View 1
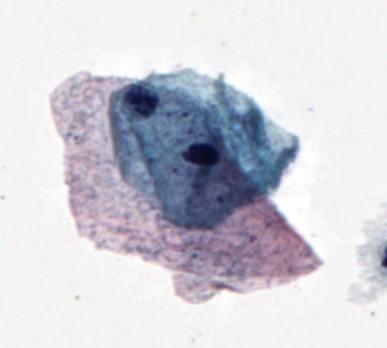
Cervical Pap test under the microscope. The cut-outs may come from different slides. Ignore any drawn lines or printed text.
This shows superficial squamous cell(s).
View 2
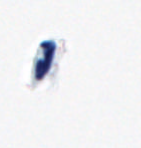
The finding here is neutrophil(s).
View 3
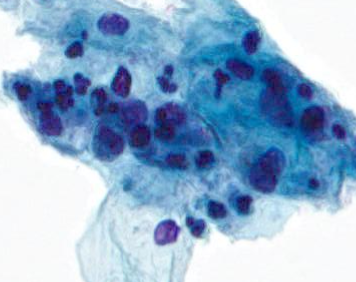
Seen here: atypical squamous cells of undetermined significance (ASC-US) (category: epithelial cell abnormality, squamous).
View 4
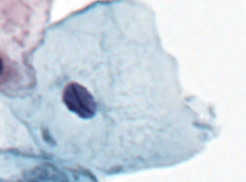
Superficial squamous cell(s).
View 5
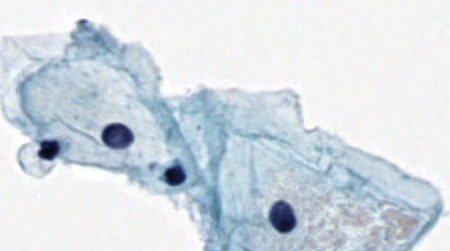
Intermediate squamous cell(s).
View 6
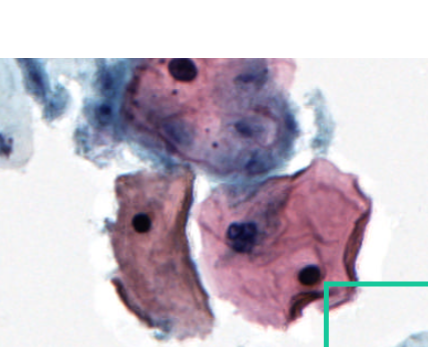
Gardnerella vaginalis (shift in flora suggestive of bacterial vaginosis).
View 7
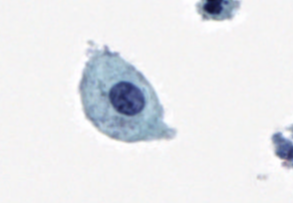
Interpretation: parabasal cell(s).
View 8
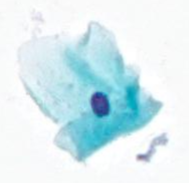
The finding here is superficial squamous cell(s).